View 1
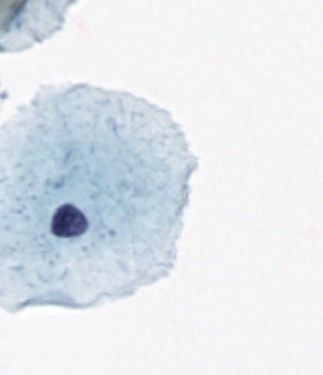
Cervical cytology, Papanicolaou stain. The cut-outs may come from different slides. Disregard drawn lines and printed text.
Read as intermediate squamous cell(s).
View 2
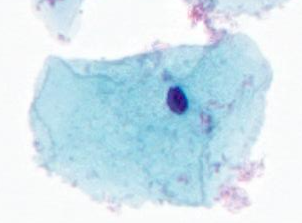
Read as superficial squamous cell(s).
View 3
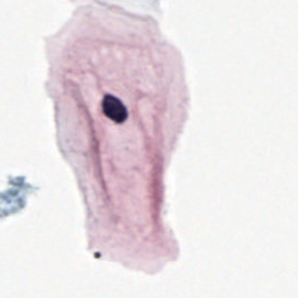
Interpretation: superficial squamous cell(s).
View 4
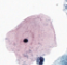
This shows superficial squamous cell(s).